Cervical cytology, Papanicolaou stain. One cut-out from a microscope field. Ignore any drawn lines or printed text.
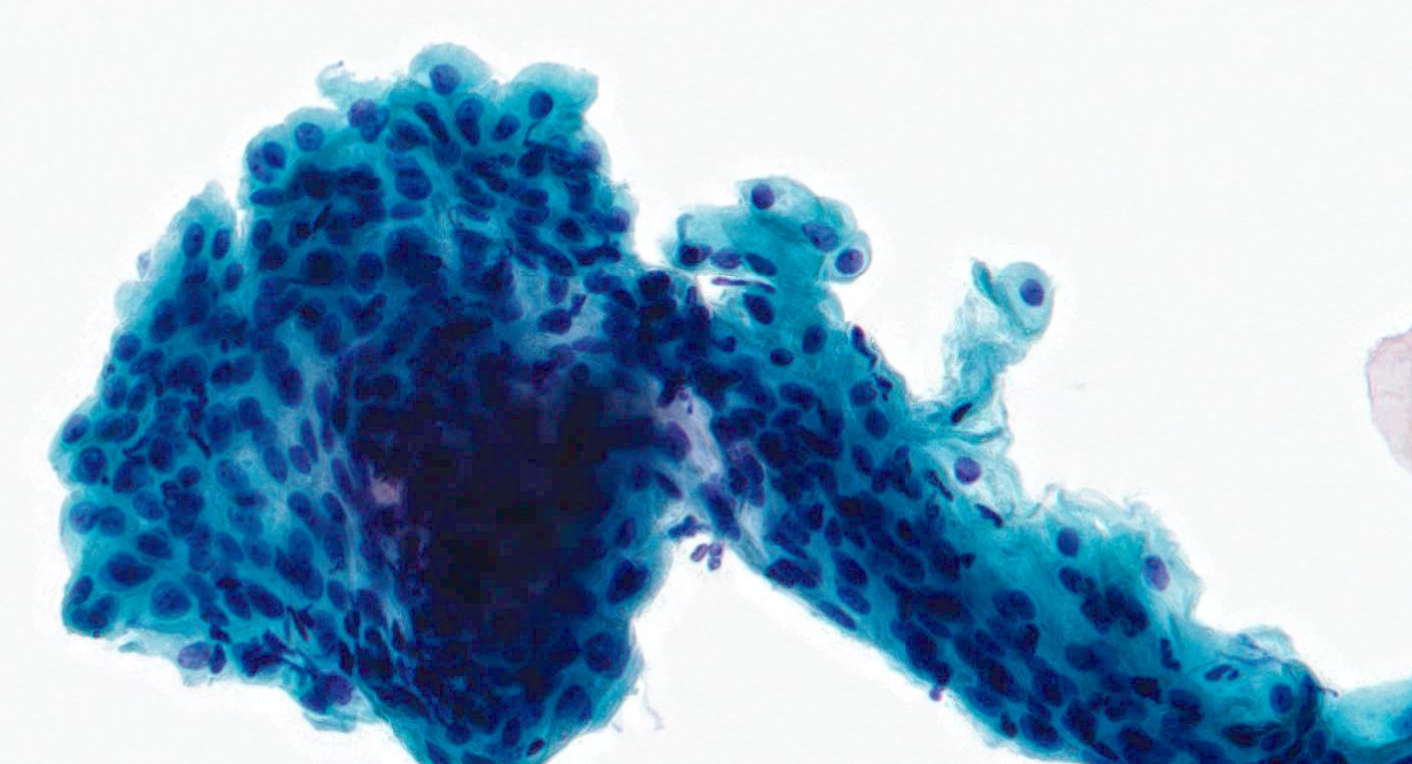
Seen here: squamous metaplasia (category: non-neoplastic finding).